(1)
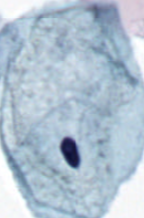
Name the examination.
Pap test, light microscopy.
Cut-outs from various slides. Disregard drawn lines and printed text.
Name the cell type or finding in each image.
Interpretation: superficial squamous cell(s).
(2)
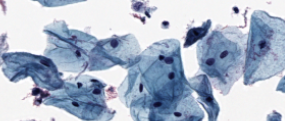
Seen here: intermediate squamous cell(s) (category: normal cellular component).